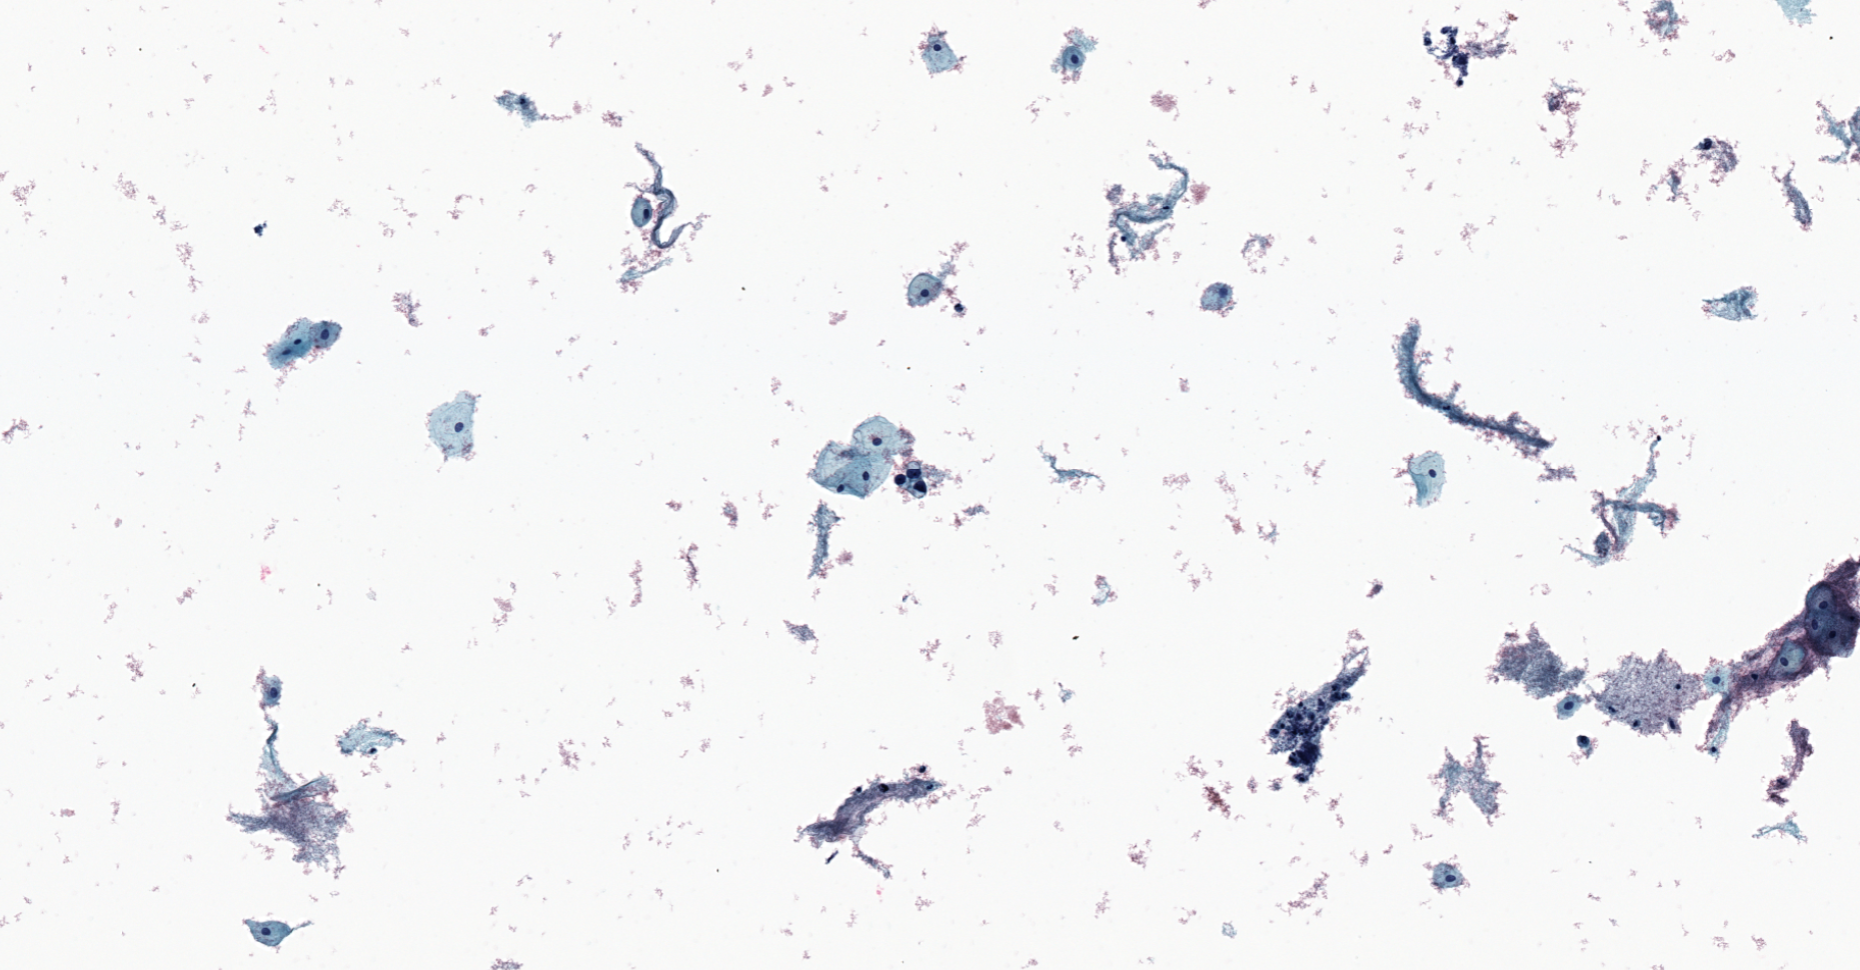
Cervical Pap test under the microscope.
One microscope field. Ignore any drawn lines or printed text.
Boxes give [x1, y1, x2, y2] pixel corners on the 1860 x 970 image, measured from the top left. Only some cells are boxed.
- [849, 424, 999, 540]: endocervical adenocarcinoma